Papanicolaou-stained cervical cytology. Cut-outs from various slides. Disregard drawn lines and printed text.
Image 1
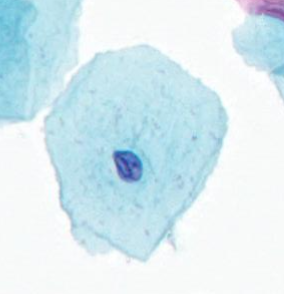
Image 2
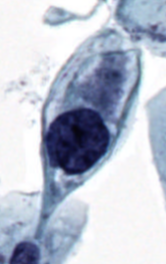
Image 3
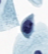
Image 1: intermediate squamous cell(s)
Image 2: HSIL
Image 3: ASC-H